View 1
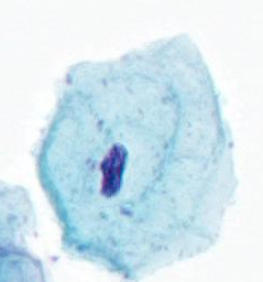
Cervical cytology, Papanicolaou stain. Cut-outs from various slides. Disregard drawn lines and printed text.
Gardnerella vaginalis (shift in flora suggestive of bacterial vaginosis). Category: organism.
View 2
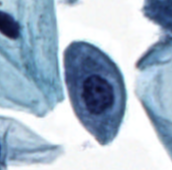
Seen here: squamous metaplasia (category: non-neoplastic finding).
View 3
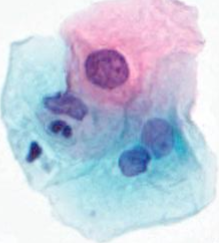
Intermediate squamous cell(s). Category: normal cellular component.
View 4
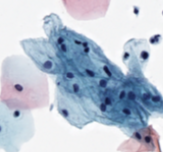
Intermediate squamous cell(s).
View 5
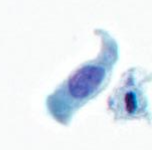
Read as endocervical cell(s).